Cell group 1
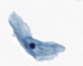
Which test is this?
Papanicolaou-stained cervical cytology.
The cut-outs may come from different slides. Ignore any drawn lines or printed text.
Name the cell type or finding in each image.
Seen here: superficial squamous cell(s) (category: normal cellular component).
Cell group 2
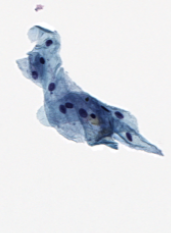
Seen here: intermediate squamous cell(s) (category: normal cellular component).
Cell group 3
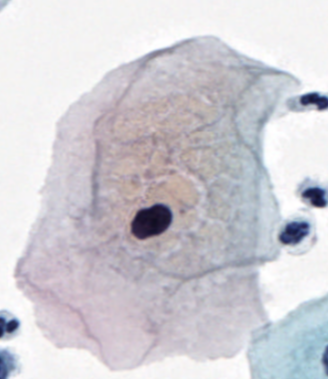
Superficial squamous cell(s). Category: normal cellular component.
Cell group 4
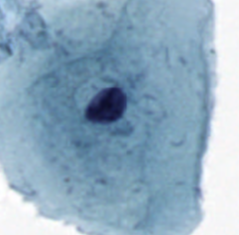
Seen here: intermediate squamous cell(s) (category: normal cellular component).
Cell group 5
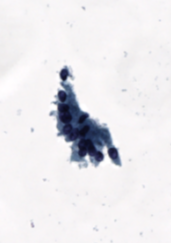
This shows atypical endocervical cells, favor neoplastic.
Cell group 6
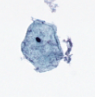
The finding here is Gardnerella vaginalis (shift in flora suggestive of bacterial vaginosis).